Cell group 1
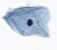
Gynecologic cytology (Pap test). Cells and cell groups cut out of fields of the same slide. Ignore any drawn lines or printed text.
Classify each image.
The finding here is superficial squamous cell(s).
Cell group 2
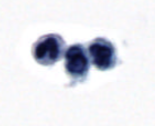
Neutrophil(s).
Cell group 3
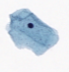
Interpretation: superficial squamous cell(s).
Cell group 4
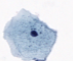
Read as superficial squamous cell(s).
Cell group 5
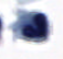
Read as neutrophil(s).
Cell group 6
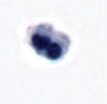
Neutrophil(s).
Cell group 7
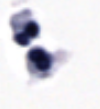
Neutrophil(s).
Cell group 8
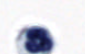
The finding here is neutrophil(s).